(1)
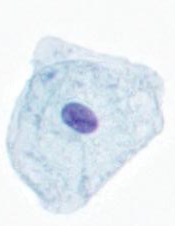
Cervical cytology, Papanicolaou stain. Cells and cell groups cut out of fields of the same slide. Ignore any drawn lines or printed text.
This shows intermediate squamous cell(s).
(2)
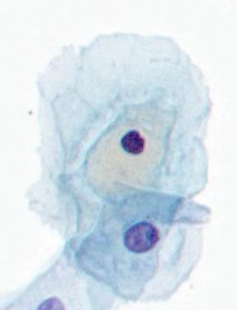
Seen here: intermediate squamous cell(s) (category: normal cellular component).
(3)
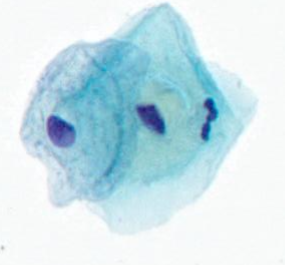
Seen here: intermediate squamous cell(s) (category: normal cellular component).
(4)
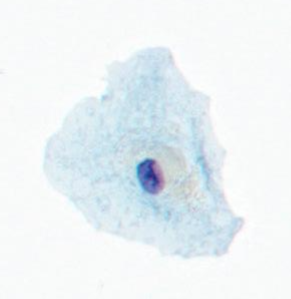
This shows intermediate squamous cell(s).
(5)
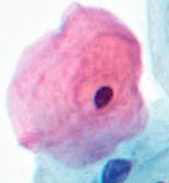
Seen here: superficial squamous cell(s) (category: normal cellular component).
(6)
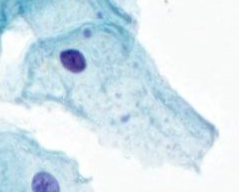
The finding here is intermediate squamous cell(s).
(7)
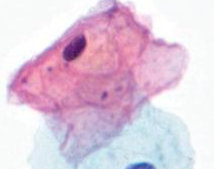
Superficial squamous cell(s). Category: normal cellular component.
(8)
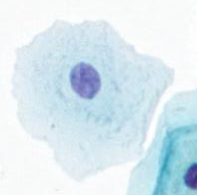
Intermediate squamous cell(s).